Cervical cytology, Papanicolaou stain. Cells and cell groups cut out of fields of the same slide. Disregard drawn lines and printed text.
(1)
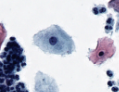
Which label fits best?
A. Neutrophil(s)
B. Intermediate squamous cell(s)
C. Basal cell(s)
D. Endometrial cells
B. Intermediate squamous cell(s)
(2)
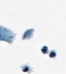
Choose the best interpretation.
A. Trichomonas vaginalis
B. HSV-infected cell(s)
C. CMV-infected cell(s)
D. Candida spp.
A. Trichomonas vaginalis
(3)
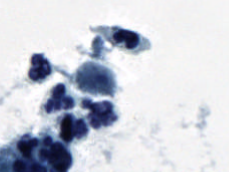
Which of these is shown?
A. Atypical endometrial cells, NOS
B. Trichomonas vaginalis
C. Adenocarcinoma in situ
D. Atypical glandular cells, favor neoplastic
B. Trichomonas vaginalis